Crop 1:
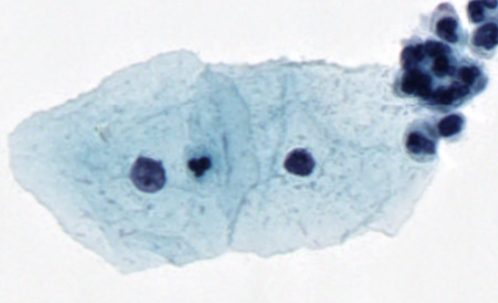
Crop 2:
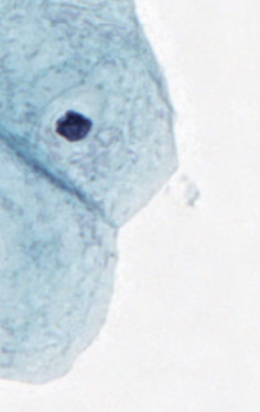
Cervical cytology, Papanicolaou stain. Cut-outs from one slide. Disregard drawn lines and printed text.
Crop 1: intermediate squamous cell(s)
Crop 2: superficial squamous cell(s)